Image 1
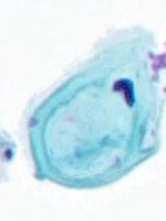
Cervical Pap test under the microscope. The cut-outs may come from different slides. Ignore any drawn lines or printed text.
Superficial squamous cell(s).
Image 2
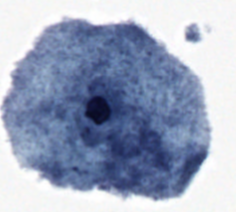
Seen here: Gardnerella vaginalis (shift in flora suggestive of bacterial vaginosis) (category: organism).
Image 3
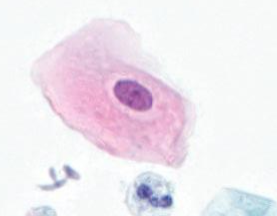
Interpretation: keratotic change.
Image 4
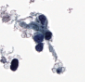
Interpretation: HSIL.
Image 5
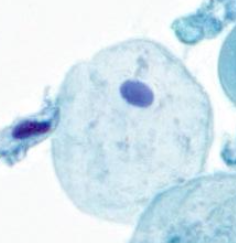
The finding here is intermediate squamous cell(s).